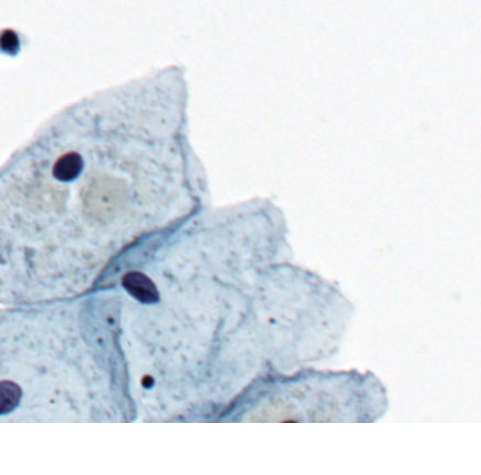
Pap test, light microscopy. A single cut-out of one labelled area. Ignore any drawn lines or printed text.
Intermediate squamous cell(s). Category: normal cellular component.